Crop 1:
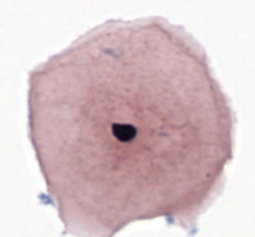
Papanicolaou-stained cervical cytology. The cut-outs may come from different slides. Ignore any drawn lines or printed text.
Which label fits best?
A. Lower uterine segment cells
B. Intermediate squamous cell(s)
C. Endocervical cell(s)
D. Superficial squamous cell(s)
D. Superficial squamous cell(s)
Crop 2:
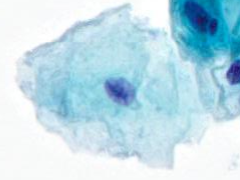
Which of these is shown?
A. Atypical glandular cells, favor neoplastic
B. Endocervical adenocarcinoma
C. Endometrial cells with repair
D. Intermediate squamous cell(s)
D. Intermediate squamous cell(s)
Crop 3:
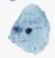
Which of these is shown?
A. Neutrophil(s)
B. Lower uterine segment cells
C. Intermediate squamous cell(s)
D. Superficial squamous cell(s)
C. Intermediate squamous cell(s)